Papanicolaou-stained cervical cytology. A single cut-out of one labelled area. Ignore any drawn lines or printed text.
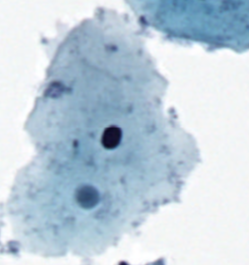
Finding: superficial squamous cell(s)
Category: normal cellular component